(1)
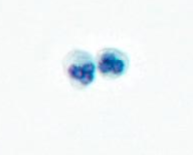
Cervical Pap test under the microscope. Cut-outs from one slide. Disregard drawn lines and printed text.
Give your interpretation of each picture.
Neutrophil(s).
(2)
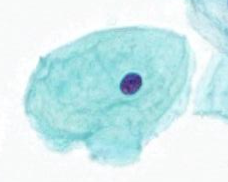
Superficial squamous cell(s).